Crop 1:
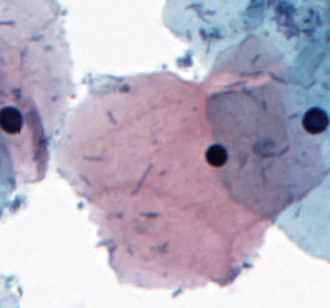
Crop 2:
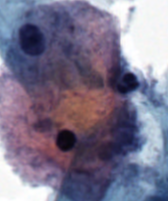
Papanicolaou-stained cervical cytology.
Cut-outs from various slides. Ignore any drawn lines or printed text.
Crop 1: superficial squamous cell(s)
Crop 2: Gardnerella vaginalis (shift in flora suggestive of bacterial vaginosis)